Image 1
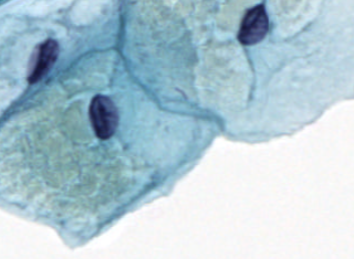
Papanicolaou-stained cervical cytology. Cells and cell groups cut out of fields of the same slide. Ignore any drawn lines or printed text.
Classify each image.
Seen here: intermediate squamous cell(s) (category: normal cellular component).
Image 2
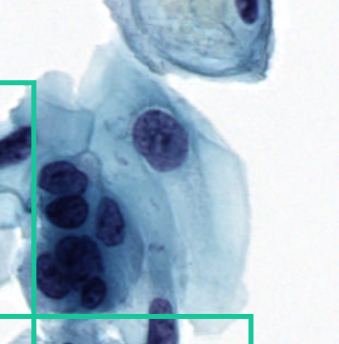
Seen here: low-grade squamous intraepithelial lesion (LSIL) (category: epithelial cell abnormality, squamous).
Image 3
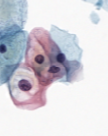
Low-grade squamous intraepithelial lesion (LSIL). Category: epithelial cell abnormality, squamous.
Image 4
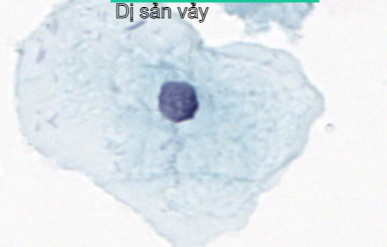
This shows intermediate squamous cell(s).
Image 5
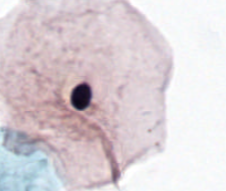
Superficial squamous cell(s).
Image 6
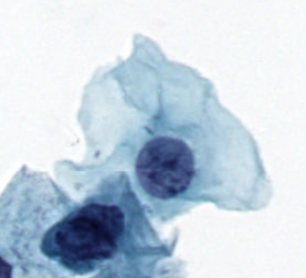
This shows atypical squamous cells of undetermined significance (ASC-US).
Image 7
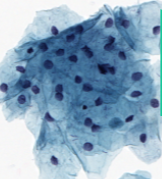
The finding here is intermediate squamous cell(s).
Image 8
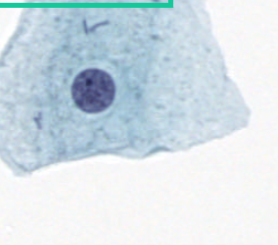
Intermediate squamous cell(s). Category: normal cellular component.